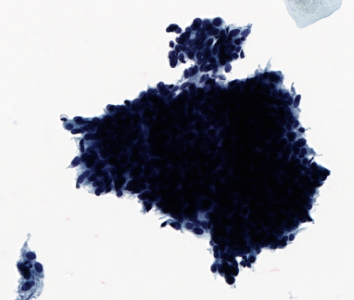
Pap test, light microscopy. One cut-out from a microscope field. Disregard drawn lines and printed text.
{"finding": "HSIL", "category": "epithelial cell abnormality, squamous"}